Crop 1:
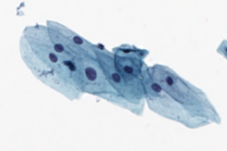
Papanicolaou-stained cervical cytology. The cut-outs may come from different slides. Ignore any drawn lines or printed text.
Intermediate squamous cell(s).
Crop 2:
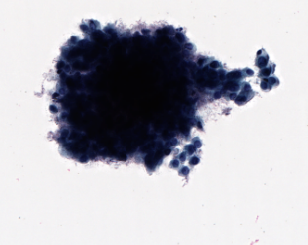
Read as ASC-H.
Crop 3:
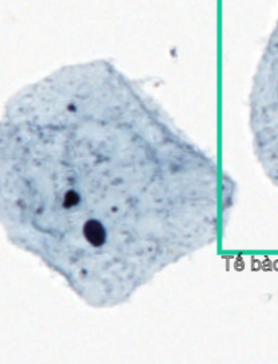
Seen here: superficial squamous cell(s) (category: normal cellular component).
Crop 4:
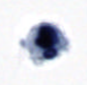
Neutrophil(s).